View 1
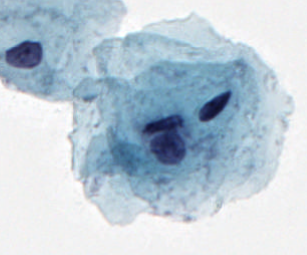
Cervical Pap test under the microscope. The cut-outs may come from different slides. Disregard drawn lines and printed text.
Finding: intermediate squamous cell(s)
Category: normal cellular component
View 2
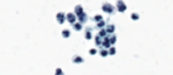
Finding: polymorphonuclear neutrophil(s)